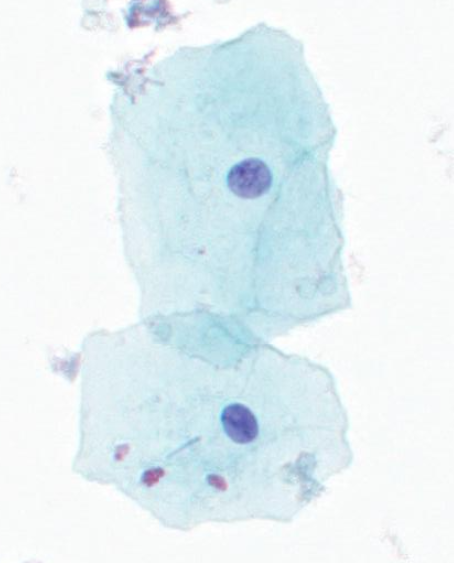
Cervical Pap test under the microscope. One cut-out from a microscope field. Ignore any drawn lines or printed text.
Interpretation: intermediate squamous cell(s).